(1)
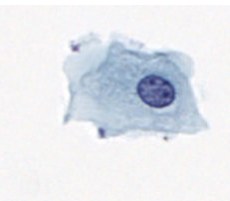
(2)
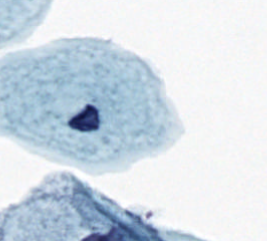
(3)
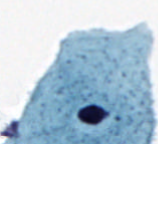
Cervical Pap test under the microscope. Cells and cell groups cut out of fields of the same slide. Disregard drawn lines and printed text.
Image 1: intermediate squamous cell(s)
Image 2: intermediate squamous cell(s)
Image 3: intermediate squamous cell(s)